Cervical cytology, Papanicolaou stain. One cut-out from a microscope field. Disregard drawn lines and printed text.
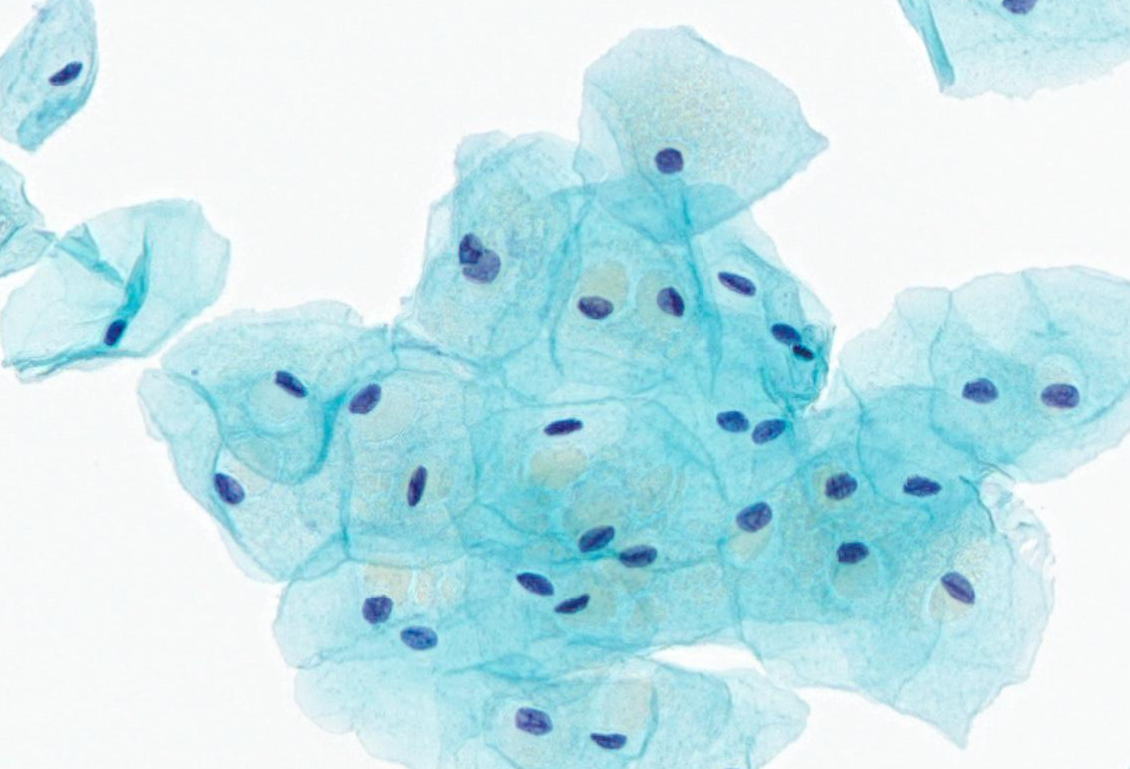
Finding: intermediate squamous cell(s)
Category: normal cellular component